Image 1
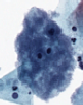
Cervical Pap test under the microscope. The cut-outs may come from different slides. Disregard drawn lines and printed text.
{"finding": "Gardnerella vaginalis", "category": "organism"}
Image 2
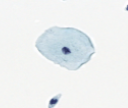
{"finding": "intermediate squamous cell(s)", "category": "normal cellular component"}